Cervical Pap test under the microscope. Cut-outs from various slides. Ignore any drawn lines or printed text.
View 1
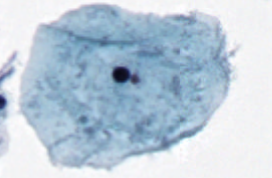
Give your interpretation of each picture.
Superficial squamous cell(s). Category: normal cellular component.
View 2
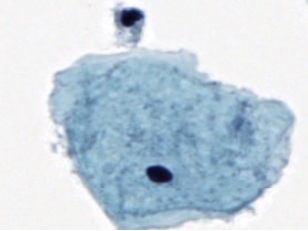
Superficial squamous cell(s). Category: normal cellular component.